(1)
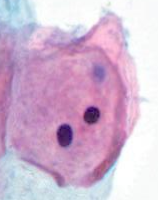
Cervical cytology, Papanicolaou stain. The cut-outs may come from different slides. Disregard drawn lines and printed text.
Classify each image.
Read as superficial squamous cell(s).
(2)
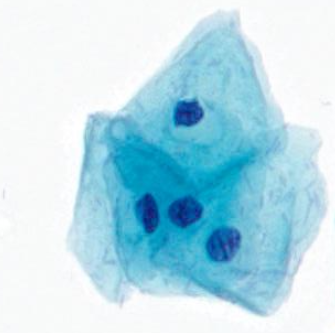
Intermediate squamous cell(s). Category: normal cellular component.
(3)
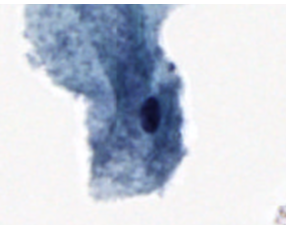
Seen here: Gardnerella vaginalis (category: organism).
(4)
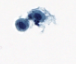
This shows parabasal cell(s).
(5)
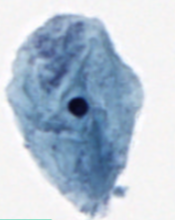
Superficial squamous cell(s).
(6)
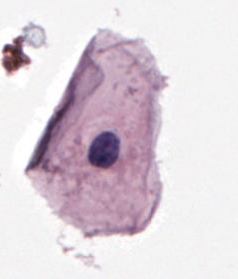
The finding here is superficial squamous cell(s).
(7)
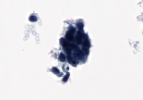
Seen here: ASC-H (category: epithelial cell abnormality, squamous).
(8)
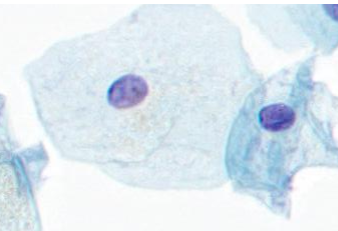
Seen here: atypical squamous cells of undetermined significance (ASC-US) (category: epithelial cell abnormality, squamous).